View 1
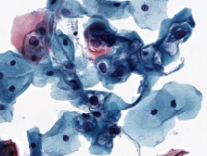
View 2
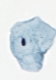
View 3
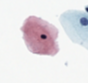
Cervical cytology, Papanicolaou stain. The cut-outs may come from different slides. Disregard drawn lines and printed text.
View 1: LSIL
View 2: superficial squamous cell(s)
View 3: superficial squamous cell(s)